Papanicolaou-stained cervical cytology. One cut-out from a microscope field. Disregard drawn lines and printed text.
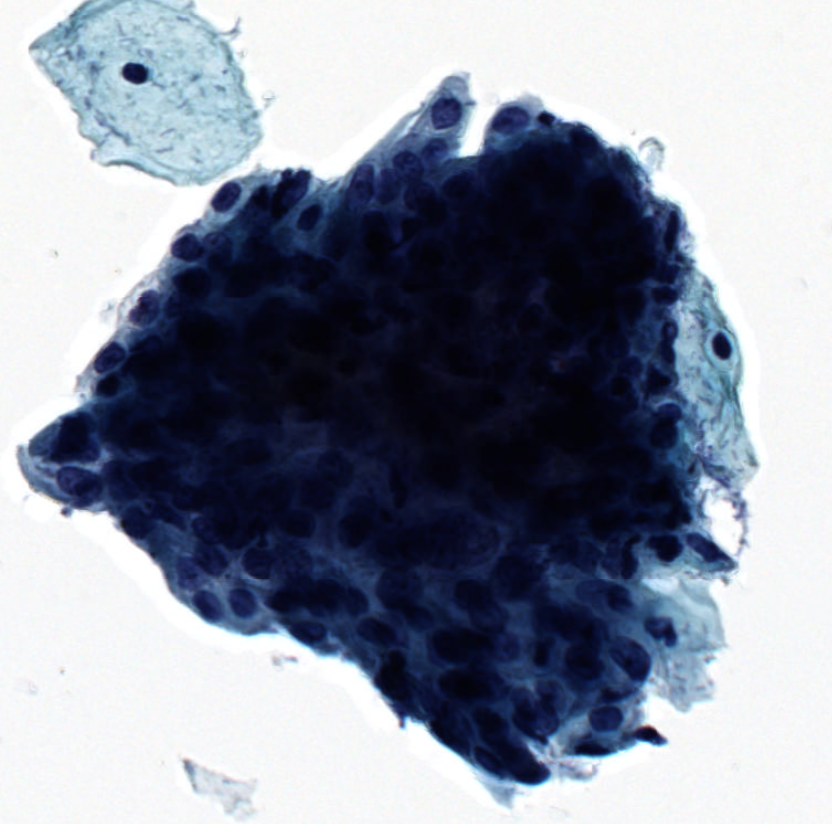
Finding: endocervical cell(s)
Category: normal cellular component